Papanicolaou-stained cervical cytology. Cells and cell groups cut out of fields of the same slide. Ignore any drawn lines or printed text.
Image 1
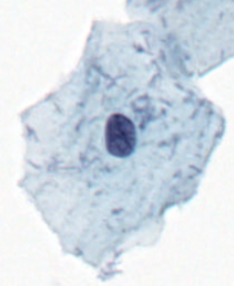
Intermediate squamous cell(s).
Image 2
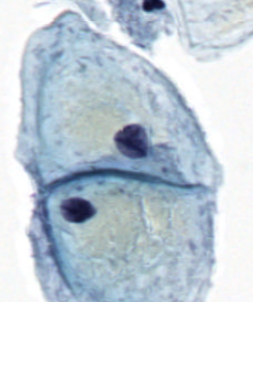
Intermediate squamous cell(s). Category: normal cellular component.
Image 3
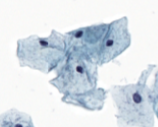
The finding here is intermediate squamous cell(s).